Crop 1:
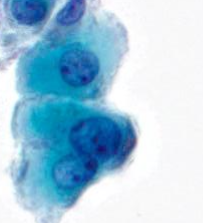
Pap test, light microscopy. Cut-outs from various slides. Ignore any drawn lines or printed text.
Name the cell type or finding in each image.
Low-grade squamous intraepithelial lesion (LSIL).
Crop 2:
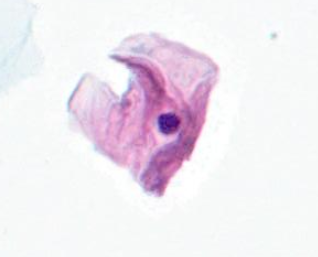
The finding here is superficial squamous cell(s).